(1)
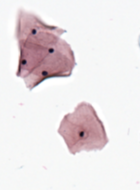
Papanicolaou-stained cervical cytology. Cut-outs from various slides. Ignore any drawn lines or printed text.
Finding: superficial squamous cell(s)
Category: normal cellular component
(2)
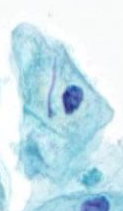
Finding: intermediate squamous cell(s)
Category: normal cellular component
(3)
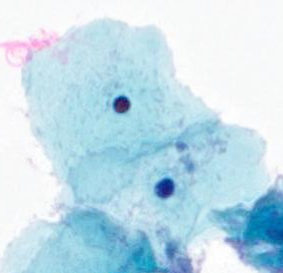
Finding: superficial squamous cell(s)
Category: normal cellular component
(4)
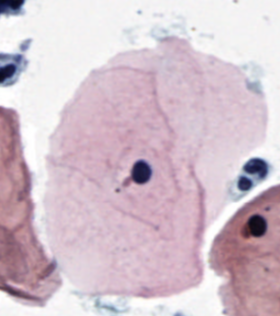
Finding: superficial squamous cell(s)
Category: normal cellular component